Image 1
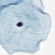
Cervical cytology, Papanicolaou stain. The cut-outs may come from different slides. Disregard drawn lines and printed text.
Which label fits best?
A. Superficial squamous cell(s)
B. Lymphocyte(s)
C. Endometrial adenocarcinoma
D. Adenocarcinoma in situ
A. Superficial squamous cell(s)
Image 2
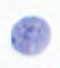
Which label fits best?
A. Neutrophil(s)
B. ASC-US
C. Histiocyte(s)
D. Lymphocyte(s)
D. Lymphocyte(s)
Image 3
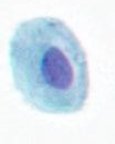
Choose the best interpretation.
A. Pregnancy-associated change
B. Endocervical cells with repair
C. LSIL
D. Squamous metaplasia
D. Squamous metaplasia